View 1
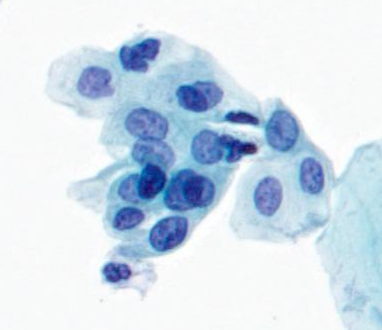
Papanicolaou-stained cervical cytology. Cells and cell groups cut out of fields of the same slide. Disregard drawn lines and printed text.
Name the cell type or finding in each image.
This shows ASC-H.
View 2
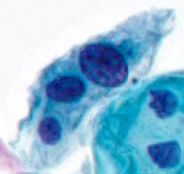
Read as high-grade squamous intraepithelial lesion (HSIL).